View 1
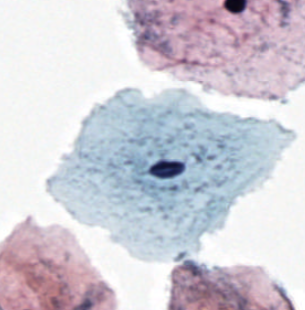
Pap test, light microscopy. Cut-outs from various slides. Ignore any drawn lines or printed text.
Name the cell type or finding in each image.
Superficial squamous cell(s).
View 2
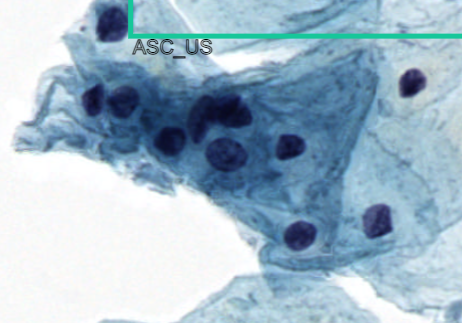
This shows intermediate squamous cell(s).
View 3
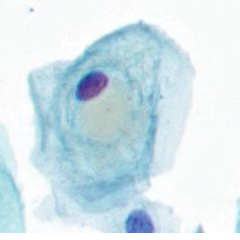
Intermediate squamous cell(s). Category: normal cellular component.
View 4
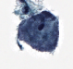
Gardnerella vaginalis (shift in flora suggestive of bacterial vaginosis). Category: organism.
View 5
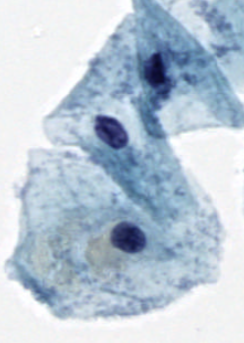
The finding here is intermediate squamous cell(s).
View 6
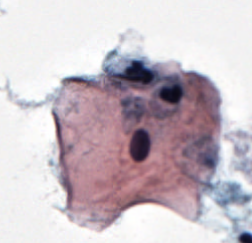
This shows superficial squamous cell(s).
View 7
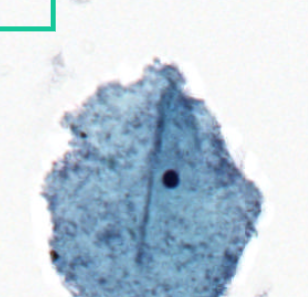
Superficial squamous cell(s).
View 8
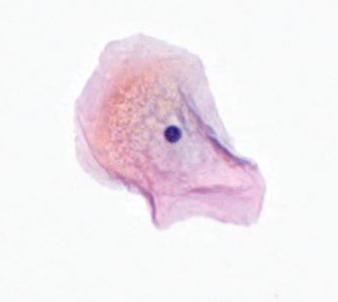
Superficial squamous cell(s).